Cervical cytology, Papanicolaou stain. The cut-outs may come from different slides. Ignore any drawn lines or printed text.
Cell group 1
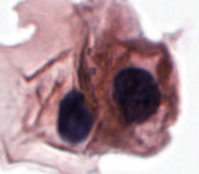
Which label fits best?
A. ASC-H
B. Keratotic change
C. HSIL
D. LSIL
D. LSIL
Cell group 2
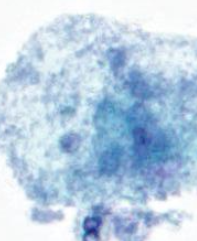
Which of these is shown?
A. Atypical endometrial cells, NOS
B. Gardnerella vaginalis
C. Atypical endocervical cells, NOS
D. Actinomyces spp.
B. Gardnerella vaginalis
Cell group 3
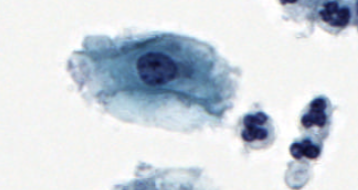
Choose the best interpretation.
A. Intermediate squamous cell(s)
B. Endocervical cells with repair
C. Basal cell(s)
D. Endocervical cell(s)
A. Intermediate squamous cell(s)